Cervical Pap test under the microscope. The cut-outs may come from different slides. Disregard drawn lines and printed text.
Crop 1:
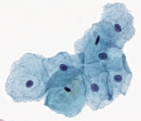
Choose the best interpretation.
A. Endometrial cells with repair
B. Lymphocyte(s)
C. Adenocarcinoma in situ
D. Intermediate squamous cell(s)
D. Intermediate squamous cell(s)
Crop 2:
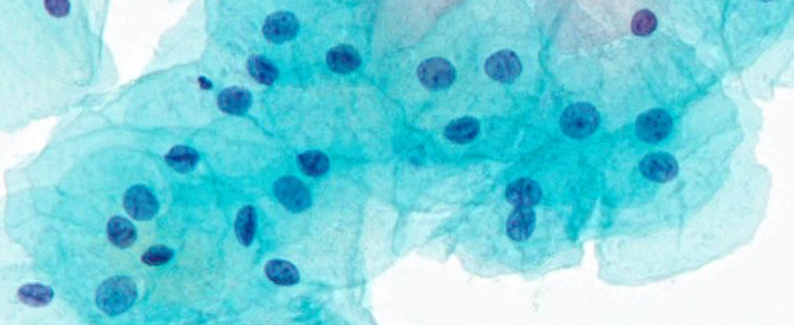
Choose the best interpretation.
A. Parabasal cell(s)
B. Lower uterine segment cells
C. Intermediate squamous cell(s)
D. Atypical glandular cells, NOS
C. Intermediate squamous cell(s)